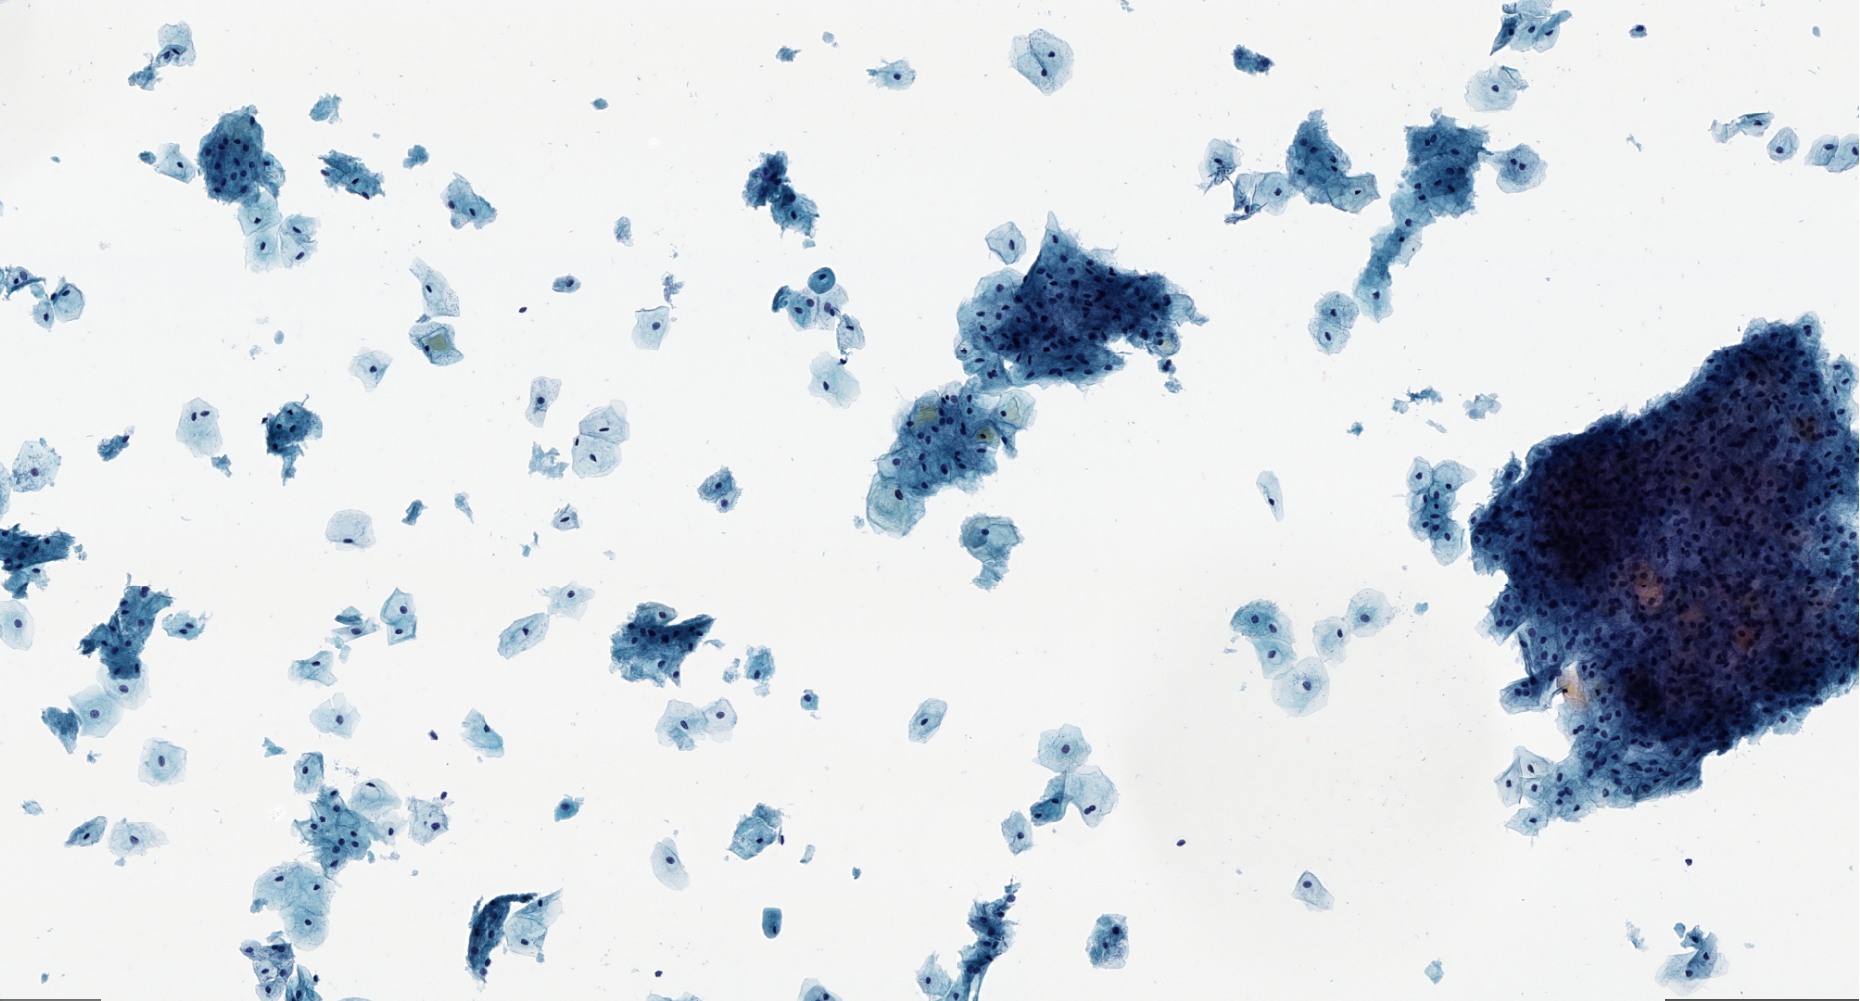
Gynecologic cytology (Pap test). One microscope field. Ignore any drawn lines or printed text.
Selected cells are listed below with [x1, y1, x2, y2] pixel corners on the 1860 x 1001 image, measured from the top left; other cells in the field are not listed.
1. Superficial squamous cell(s): [556, 393, 648, 494]
2. Candida spp.: [1191, 150, 1284, 237]
3. Superficial squamous cell(s): [1203, 558, 1444, 725]